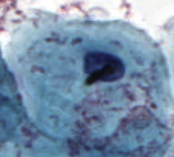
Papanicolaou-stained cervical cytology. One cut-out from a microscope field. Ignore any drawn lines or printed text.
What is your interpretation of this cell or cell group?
Read as intermediate squamous cell(s).